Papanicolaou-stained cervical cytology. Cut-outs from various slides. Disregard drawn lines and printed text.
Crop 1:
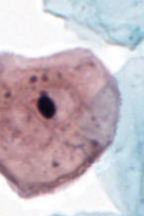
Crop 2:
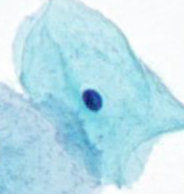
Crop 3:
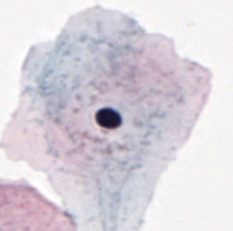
Crop 1: superficial squamous cell(s)
Crop 2: superficial squamous cell(s)
Crop 3: superficial squamous cell(s)